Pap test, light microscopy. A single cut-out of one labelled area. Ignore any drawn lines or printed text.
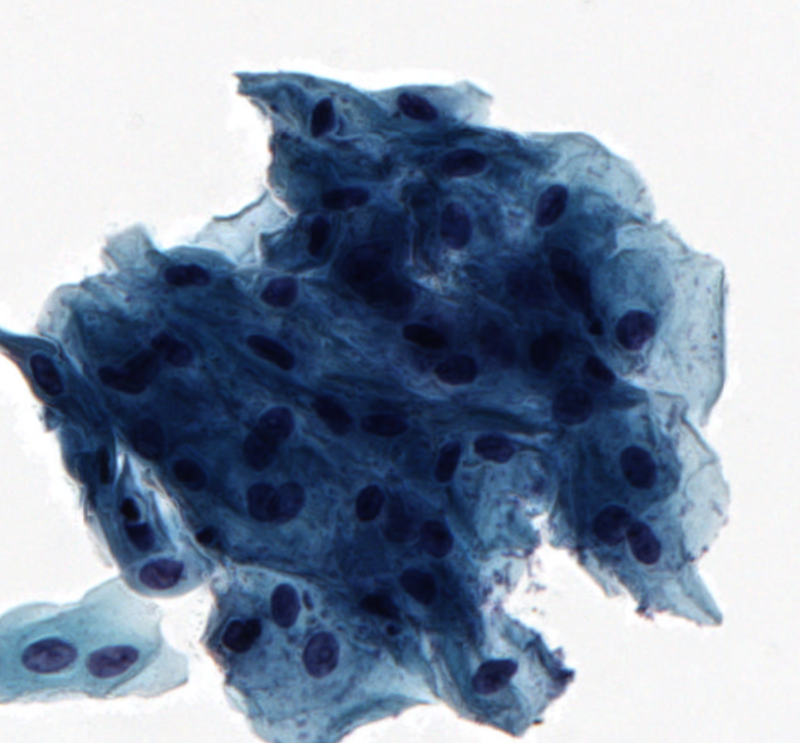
Finding: intermediate squamous cell(s)
Category: normal cellular component